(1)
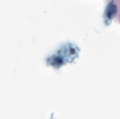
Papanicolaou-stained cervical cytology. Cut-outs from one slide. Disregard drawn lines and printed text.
Read as Trichomonas vaginalis.
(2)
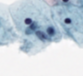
Trichomonas vaginalis. Category: organism.
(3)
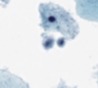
Read as Trichomonas vaginalis.
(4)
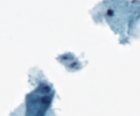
Interpretation: Trichomonas vaginalis.
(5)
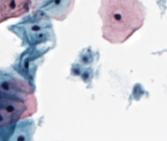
Seen here: Trichomonas vaginalis (category: organism).